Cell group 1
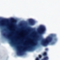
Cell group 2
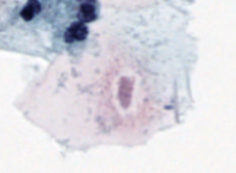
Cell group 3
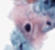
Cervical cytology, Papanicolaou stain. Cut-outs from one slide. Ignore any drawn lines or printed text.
Cell group 1: endocervical glandular cell(s)
Cell group 2: squamous cell(s) with a perinuclear halo
Cell group 3: squamous cell(s) with a perinuclear halo